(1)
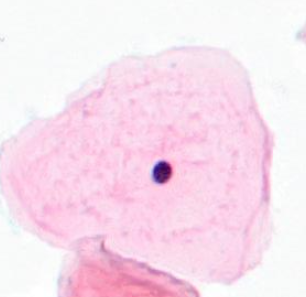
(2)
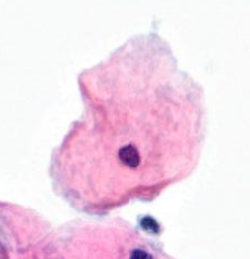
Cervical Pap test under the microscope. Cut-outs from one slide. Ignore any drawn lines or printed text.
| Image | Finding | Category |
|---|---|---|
| 1 | superficial squamous cell(s) | normal cellular component |
| 2 | superficial squamous cell(s) | normal cellular component |